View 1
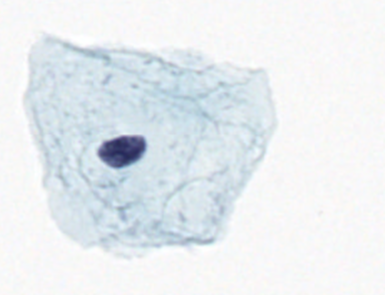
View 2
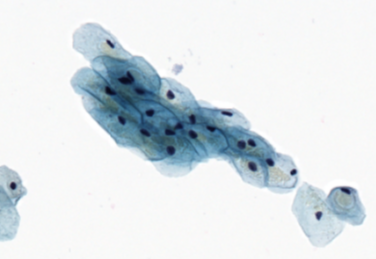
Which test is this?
Papanicolaou-stained cervical cytology.
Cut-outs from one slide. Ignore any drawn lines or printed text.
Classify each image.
View 1: intermediate squamous cell(s)
View 2: intermediate squamous cell(s)